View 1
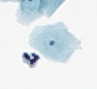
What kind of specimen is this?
Cervical Pap test under the microscope.
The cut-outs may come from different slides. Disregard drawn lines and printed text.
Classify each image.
Read as superficial squamous cell(s).
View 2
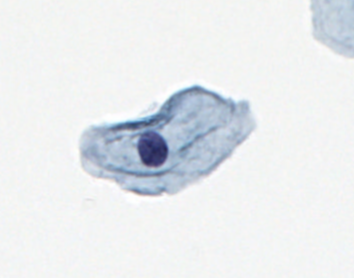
Intermediate squamous cell(s). Category: normal cellular component.
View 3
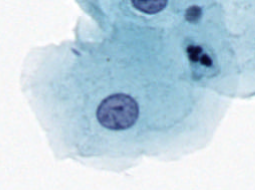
Interpretation: intermediate squamous cell(s).
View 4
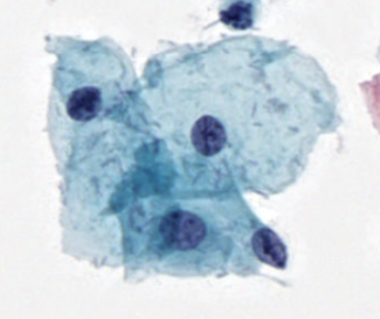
Read as intermediate squamous cell(s).
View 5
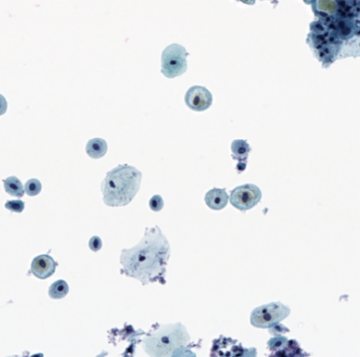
Read as parabasal cell(s).
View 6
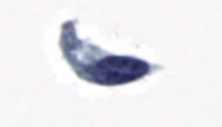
Read as endocervical cell(s).